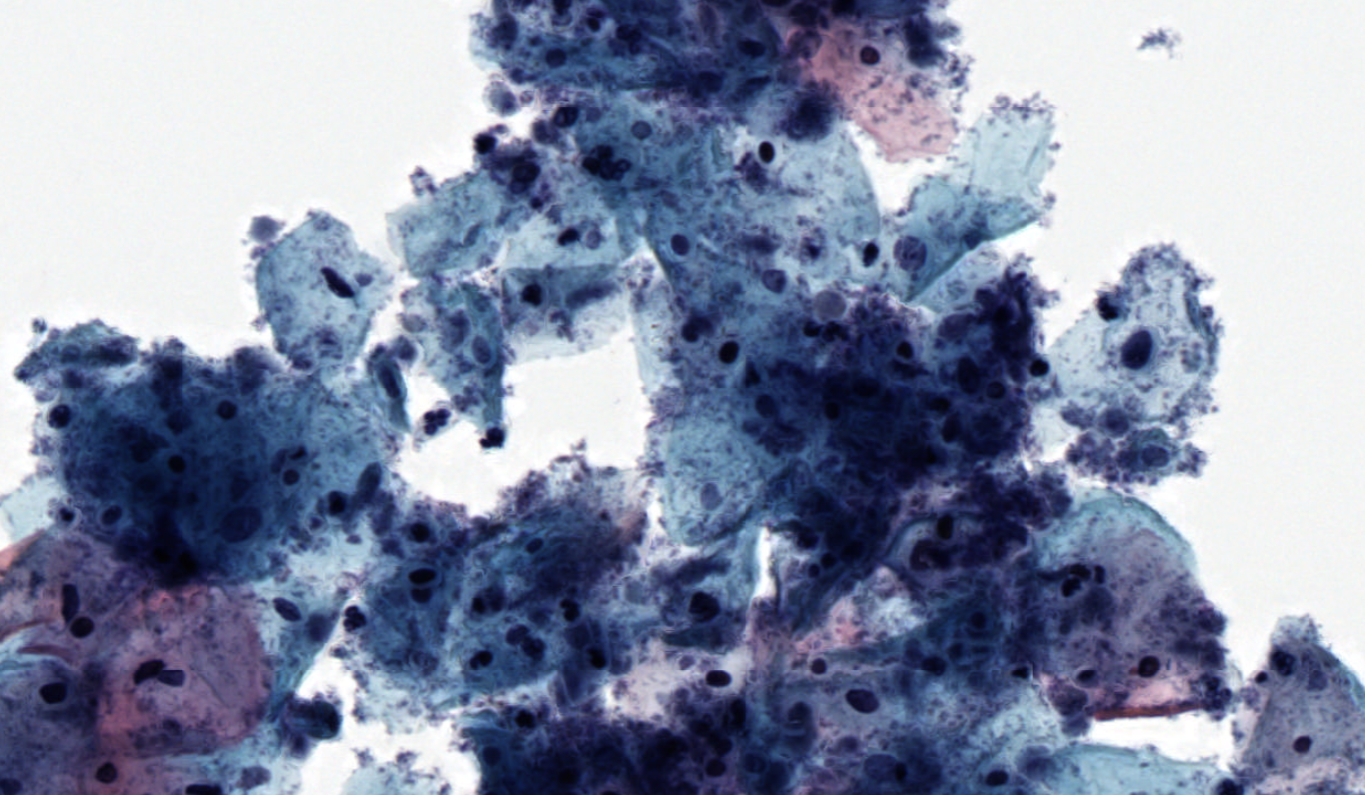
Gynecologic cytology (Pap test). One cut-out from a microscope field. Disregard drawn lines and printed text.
Read as shift in flora suggestive of bacterial vaginosis.